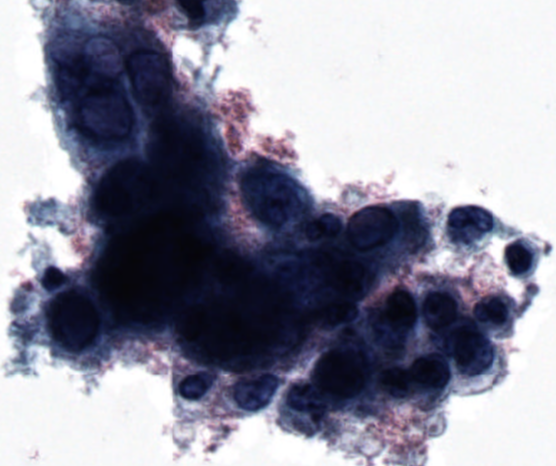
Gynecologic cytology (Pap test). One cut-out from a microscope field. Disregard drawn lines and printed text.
Read as cellular changes consistent with herpes simplex virus.